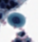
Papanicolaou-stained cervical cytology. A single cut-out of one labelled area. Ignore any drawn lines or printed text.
{"finding": "parabasal cell(s)", "category": "normal cellular component"}